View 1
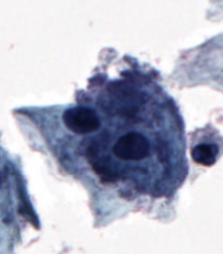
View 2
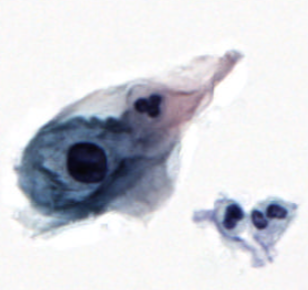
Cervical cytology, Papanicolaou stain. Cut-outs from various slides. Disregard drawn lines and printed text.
View 1: shift in flora suggestive of bacterial vaginosis
View 2: low-grade squamous intraepithelial lesion (LSIL)